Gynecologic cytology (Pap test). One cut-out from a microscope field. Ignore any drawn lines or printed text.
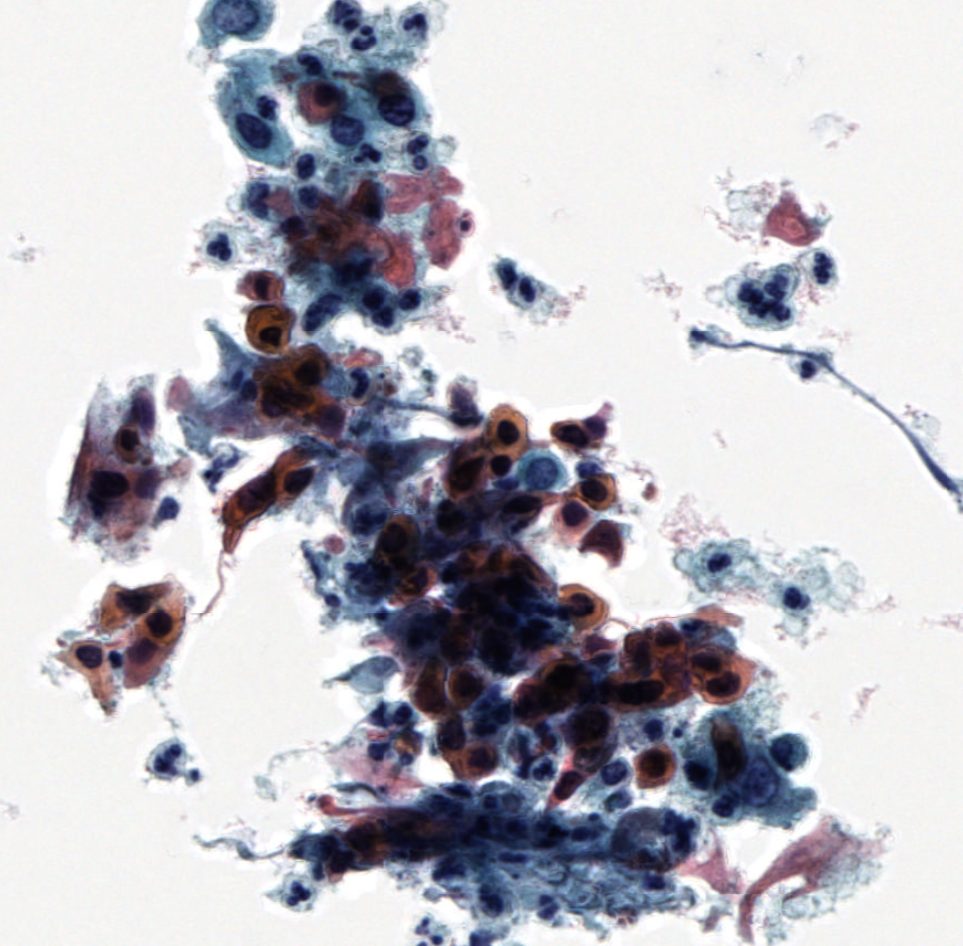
The finding here is squamous cell carcinoma (SCC).